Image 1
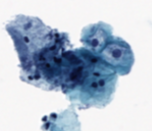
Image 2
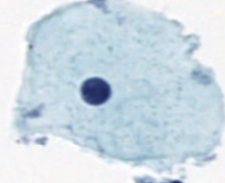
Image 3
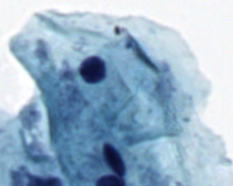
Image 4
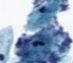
Gynecologic cytology (Pap test).
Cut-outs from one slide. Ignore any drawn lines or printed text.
Image 1: Gardnerella vaginalis
Image 2: intermediate squamous cell(s)
Image 3: superficial squamous cell(s)
Image 4: Gardnerella vaginalis